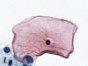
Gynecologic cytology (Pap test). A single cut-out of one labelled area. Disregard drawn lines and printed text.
The finding here is superficial squamous cell(s).